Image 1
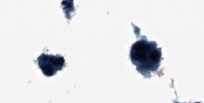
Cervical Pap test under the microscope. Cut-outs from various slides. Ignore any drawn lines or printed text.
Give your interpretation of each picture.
Seen here: atypical glandular cells, favor neoplastic (category: epithelial cell abnormality, glandular).
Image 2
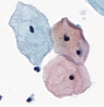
This shows superficial squamous cell(s).
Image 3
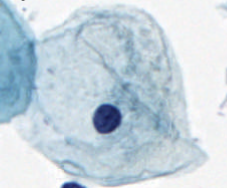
Intermediate squamous cell(s).
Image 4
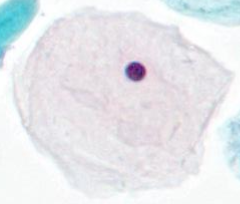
Superficial squamous cell(s). Category: normal cellular component.